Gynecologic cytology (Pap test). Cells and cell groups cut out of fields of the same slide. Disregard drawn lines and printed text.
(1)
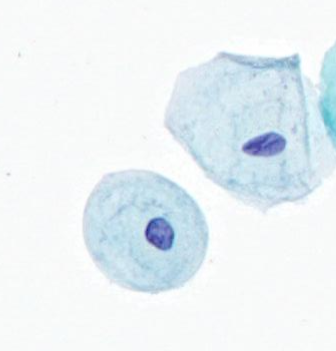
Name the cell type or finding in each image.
Interpretation: intermediate squamous cell(s).
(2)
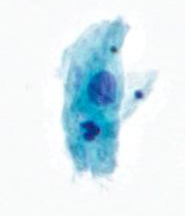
Intermediate squamous cell(s).
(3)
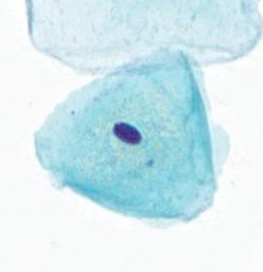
Superficial squamous cell(s).
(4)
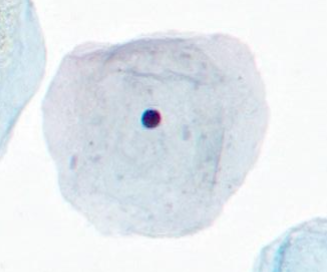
Seen here: superficial squamous cell(s) (category: normal cellular component).